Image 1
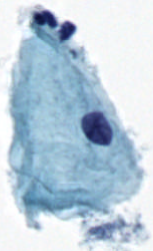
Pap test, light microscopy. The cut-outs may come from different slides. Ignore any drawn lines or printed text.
Intermediate squamous cell(s). Category: normal cellular component.
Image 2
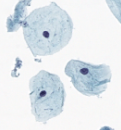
Read as superficial squamous cell(s).
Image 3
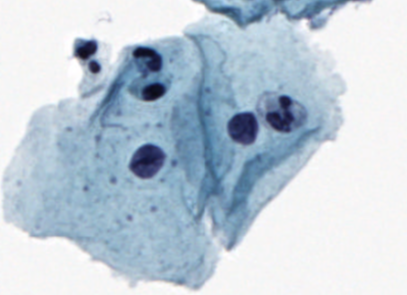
This shows intermediate squamous cell(s).
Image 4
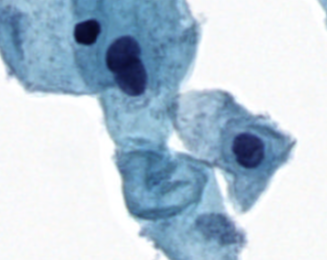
This shows intermediate squamous cell(s).
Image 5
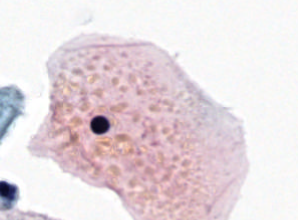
Interpretation: superficial squamous cell(s).